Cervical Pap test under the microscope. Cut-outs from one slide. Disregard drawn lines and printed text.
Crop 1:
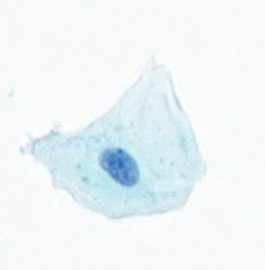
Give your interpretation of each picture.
This shows intermediate squamous cell(s).
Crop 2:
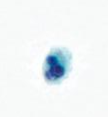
This shows neutrophil(s).
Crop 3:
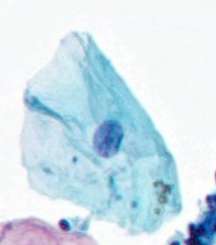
Intermediate squamous cell(s).
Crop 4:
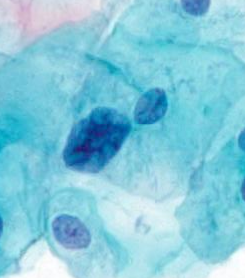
The finding here is ASC-US.